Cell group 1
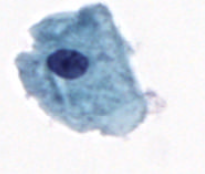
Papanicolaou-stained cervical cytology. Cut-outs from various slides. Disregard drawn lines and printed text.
Finding: intermediate squamous cell(s)
Category: normal cellular component
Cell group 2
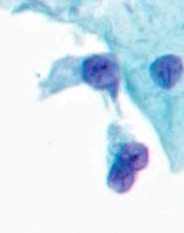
Finding: LSIL
Category: epithelial cell abnormality, squamous
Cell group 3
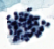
Finding: neutrophil(s)
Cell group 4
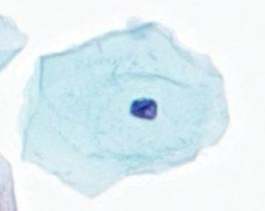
Finding: intermediate squamous cell(s)
Category: normal cellular component
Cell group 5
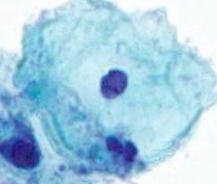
Finding: superficial squamous cell(s)
Category: normal cellular component